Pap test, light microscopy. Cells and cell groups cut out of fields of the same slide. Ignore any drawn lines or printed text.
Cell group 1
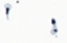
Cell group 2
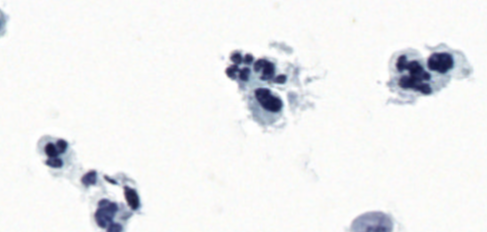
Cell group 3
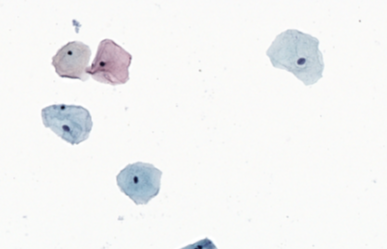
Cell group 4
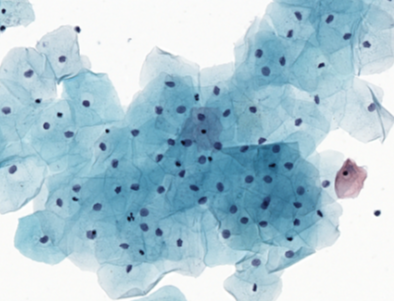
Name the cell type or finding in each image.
Cell group 1: endocervical cell(s)
Cell group 2: polymorphonuclear neutrophil(s)
Cell group 3: superficial squamous cell(s)
Cell group 4: superficial squamous cell(s)